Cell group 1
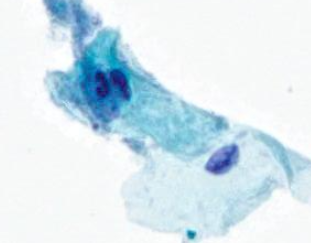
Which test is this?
Cervical cytology, Papanicolaou stain.
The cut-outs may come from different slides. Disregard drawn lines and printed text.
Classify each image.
Seen here: superficial squamous cell(s) (category: normal cellular component).
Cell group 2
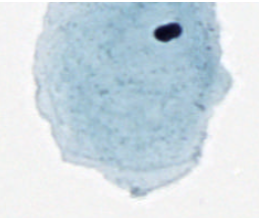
This shows superficial squamous cell(s).
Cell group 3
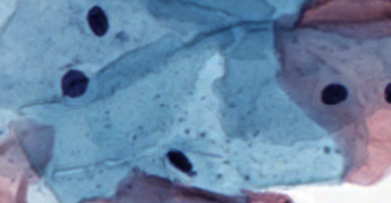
The finding here is superficial squamous cell(s).
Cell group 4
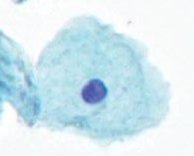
Intermediate squamous cell(s).